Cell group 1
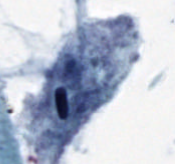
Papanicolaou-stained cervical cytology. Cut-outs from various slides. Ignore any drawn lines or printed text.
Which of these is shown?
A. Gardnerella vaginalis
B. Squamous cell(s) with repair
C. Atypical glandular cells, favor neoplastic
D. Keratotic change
A. Gardnerella vaginalis
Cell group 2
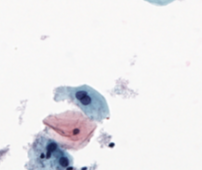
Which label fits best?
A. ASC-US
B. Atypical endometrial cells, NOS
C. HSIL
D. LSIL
D. LSIL
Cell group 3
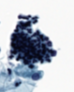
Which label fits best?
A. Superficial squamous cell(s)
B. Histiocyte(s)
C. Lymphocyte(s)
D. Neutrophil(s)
D. Neutrophil(s)